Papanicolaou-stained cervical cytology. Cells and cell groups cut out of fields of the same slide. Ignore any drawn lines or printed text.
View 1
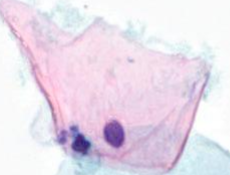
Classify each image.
This shows superficial squamous cell(s).
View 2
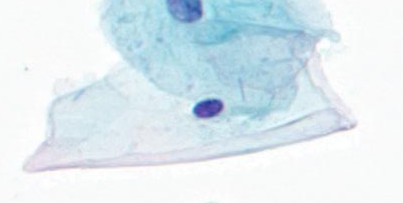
Seen here: superficial squamous cell(s) (category: normal cellular component).
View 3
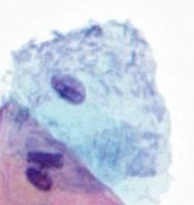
Read as Gardnerella vaginalis (shift in flora suggestive of bacterial vaginosis).
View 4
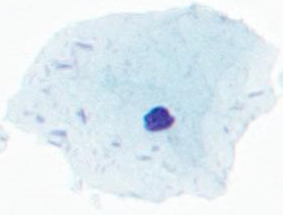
Seen here: superficial squamous cell(s) (category: normal cellular component).
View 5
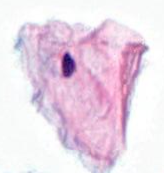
This shows superficial squamous cell(s).